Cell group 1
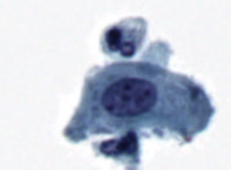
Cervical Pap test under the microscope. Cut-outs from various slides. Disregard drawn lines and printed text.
Seen here: squamous metaplasia (category: non-neoplastic finding).
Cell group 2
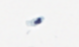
Interpretation: endocervical glandular cell(s).
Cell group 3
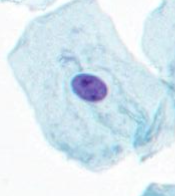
Read as intermediate squamous cell(s).
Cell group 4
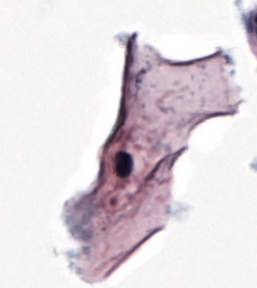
Read as superficial squamous cell(s).
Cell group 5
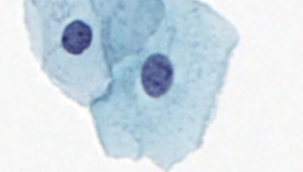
This shows intermediate squamous cell(s).
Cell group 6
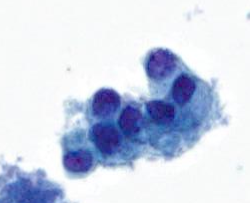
Seen here: endocervical glandular cell(s) (category: normal cellular component).